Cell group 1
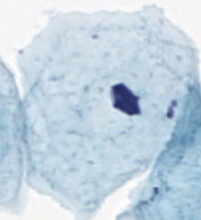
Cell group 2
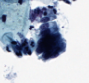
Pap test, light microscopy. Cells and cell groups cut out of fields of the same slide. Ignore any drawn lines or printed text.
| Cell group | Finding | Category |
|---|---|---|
| 1 | intermediate squamous cell(s) | normal cellular component |
| 2 | endocervical glandular cell(s) | normal cellular component |